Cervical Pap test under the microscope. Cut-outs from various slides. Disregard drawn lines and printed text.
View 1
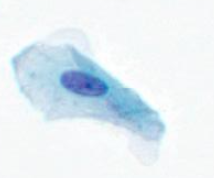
The finding here is intermediate squamous cell(s).
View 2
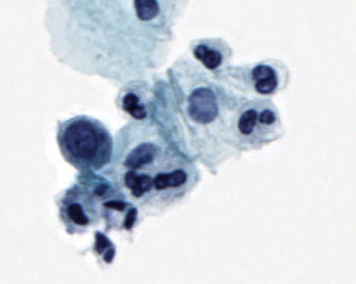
Seen here: intermediate squamous cell(s) (category: normal cellular component).
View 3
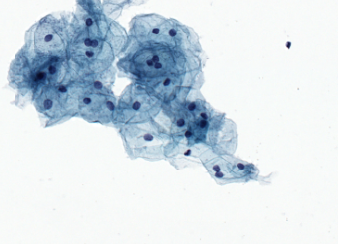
Read as superficial squamous cell(s).
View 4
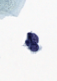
HSIL.
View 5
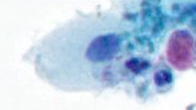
Interpretation: intermediate squamous cell(s).